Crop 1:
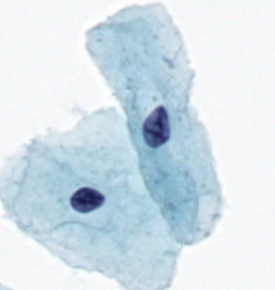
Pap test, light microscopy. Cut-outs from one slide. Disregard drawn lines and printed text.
{"finding": "intermediate squamous cell(s)", "category": "normal cellular component"}
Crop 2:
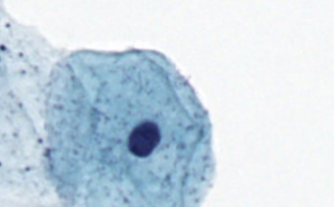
{"finding": "intermediate squamous cell(s)", "category": "normal cellular component"}